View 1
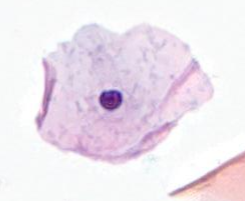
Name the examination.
Cervical cytology, Papanicolaou stain.
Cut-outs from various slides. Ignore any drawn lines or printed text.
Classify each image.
Interpretation: superficial squamous cell(s).
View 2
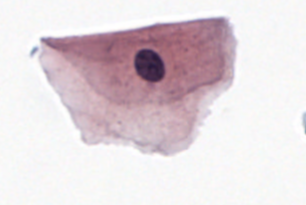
Seen here: intermediate squamous cell(s) (category: normal cellular component).
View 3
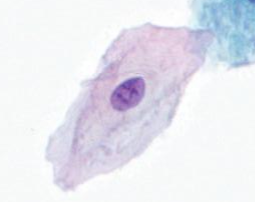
Interpretation: superficial squamous cell(s).
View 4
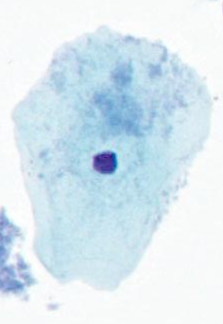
Interpretation: intermediate squamous cell(s).
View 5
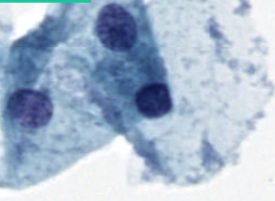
Seen here: intermediate squamous cell(s) (category: normal cellular component).
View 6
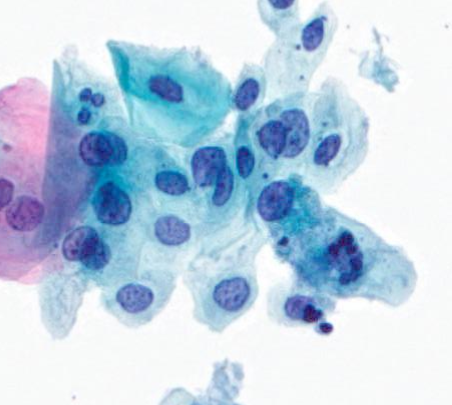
Seen here: atypical squamous cells, cannot exclude HSIL (ASC-H) (category: epithelial cell abnormality, squamous).
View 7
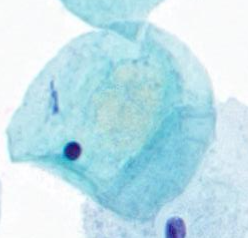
Read as superficial squamous cell(s).
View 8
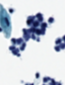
Polymorphonuclear neutrophil(s).